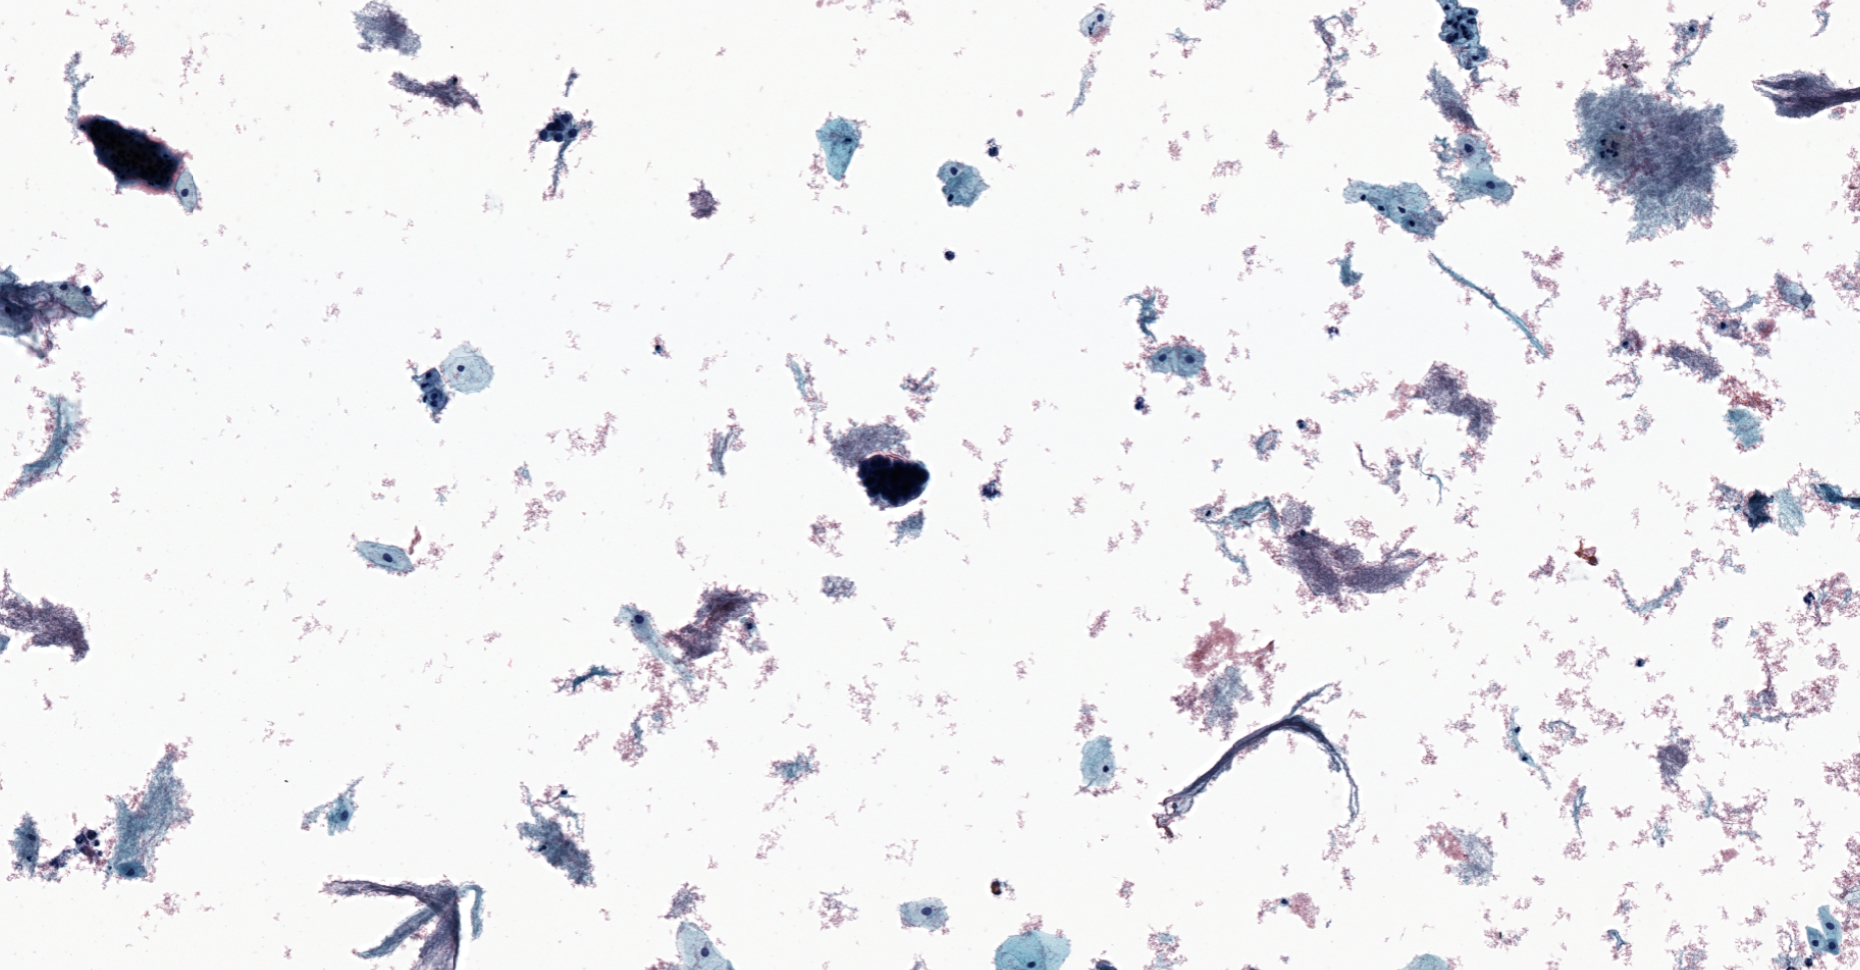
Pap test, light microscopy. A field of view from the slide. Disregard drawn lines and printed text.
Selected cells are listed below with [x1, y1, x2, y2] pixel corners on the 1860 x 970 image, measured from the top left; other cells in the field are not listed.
1. Atypical glandular cells, not otherwise specified (AGC-NOS): [527, 104, 604, 158]